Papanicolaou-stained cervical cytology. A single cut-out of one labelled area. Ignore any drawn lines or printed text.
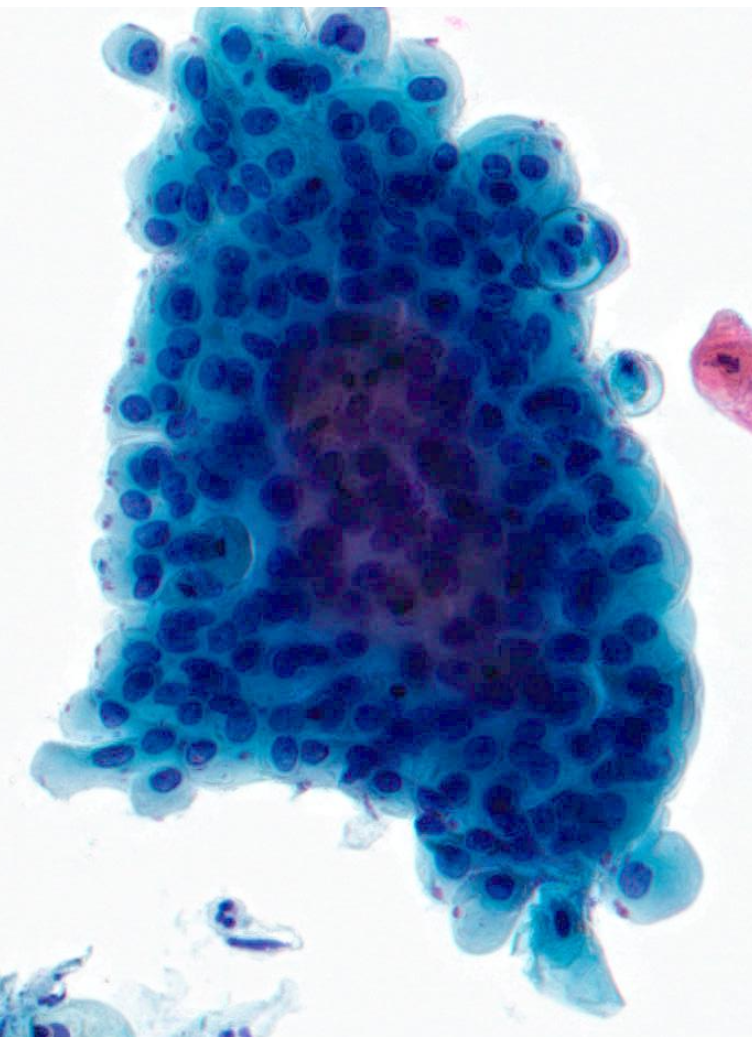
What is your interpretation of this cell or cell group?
Read as squamous metaplasia.